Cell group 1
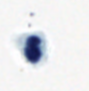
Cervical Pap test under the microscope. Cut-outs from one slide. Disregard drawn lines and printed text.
Polymorphonuclear neutrophil(s).
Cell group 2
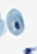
Parabasal cell(s). Category: normal cellular component.
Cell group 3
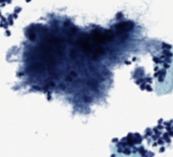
The finding here is Actinomyces spp.